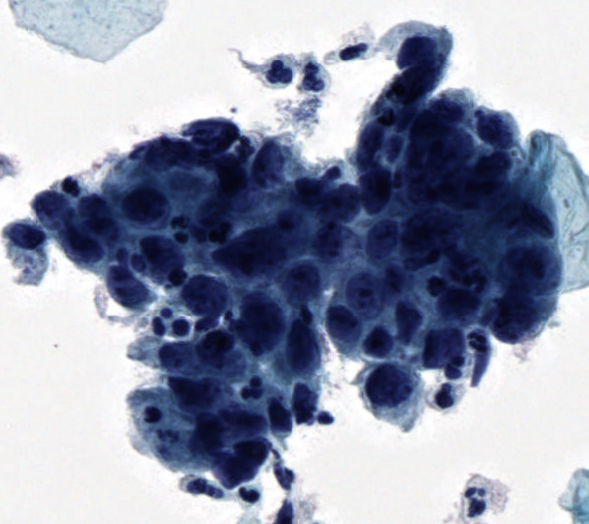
Pap test, light microscopy.
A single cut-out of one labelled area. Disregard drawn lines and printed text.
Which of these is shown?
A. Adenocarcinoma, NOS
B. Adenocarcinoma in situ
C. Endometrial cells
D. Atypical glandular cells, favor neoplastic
D. Atypical glandular cells, favor neoplastic